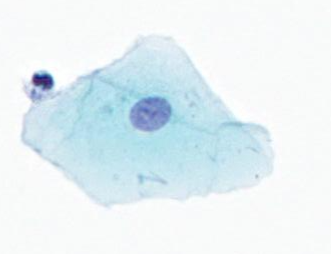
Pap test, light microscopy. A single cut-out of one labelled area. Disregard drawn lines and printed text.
Finding: intermediate squamous cell(s)
Category: normal cellular component